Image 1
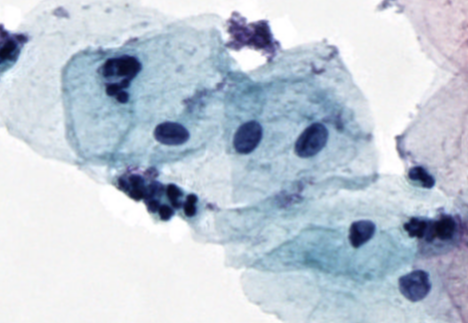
Cervical Pap test under the microscope.
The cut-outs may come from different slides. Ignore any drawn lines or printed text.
This shows intermediate squamous cell(s).
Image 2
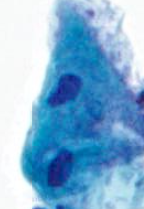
This shows shift in flora suggestive of bacterial vaginosis.